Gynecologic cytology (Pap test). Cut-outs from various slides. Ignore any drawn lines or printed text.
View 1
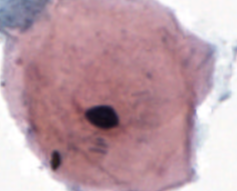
Finding: superficial squamous cell(s)
Category: normal cellular component
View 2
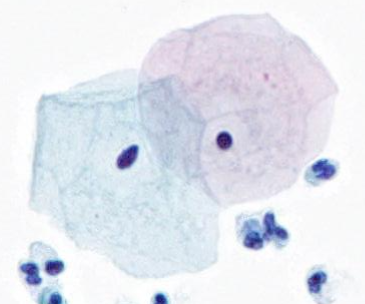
Finding: superficial squamous cell(s)
Category: normal cellular component
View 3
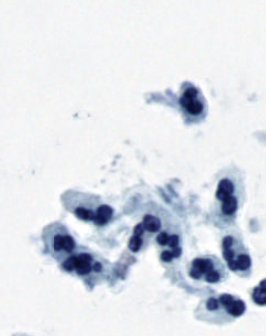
Finding: neutrophil(s)
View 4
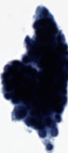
Finding: atypical squamous cells, cannot exclude HSIL (ASC-H)
Category: epithelial cell abnormality, squamous
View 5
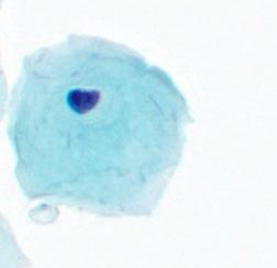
Finding: superficial squamous cell(s)
Category: normal cellular component
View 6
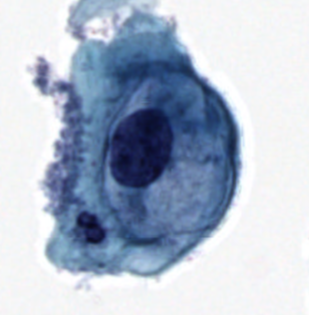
Finding: LSIL
Category: epithelial cell abnormality, squamous
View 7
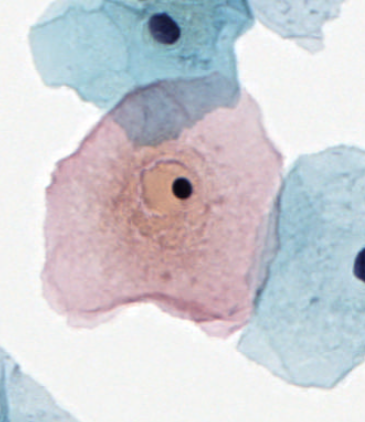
Finding: superficial squamous cell(s)
Category: normal cellular component
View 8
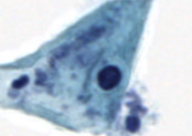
Finding: superficial squamous cell(s)
Category: normal cellular component